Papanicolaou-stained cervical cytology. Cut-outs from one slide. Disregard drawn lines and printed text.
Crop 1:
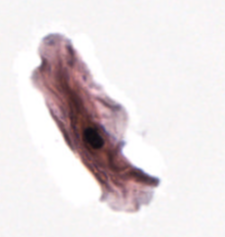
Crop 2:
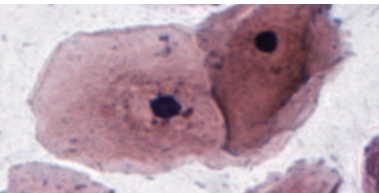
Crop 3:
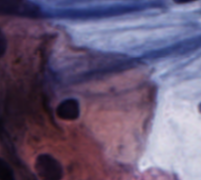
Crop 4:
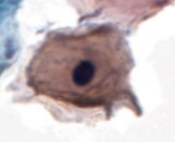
{"crop_1": "superficial squamous cell(s)", "crop_2": "superficial squamous cell(s)", "crop_3": "superficial squamous cell(s)", "crop_4": "superficial squamous cell(s)"}